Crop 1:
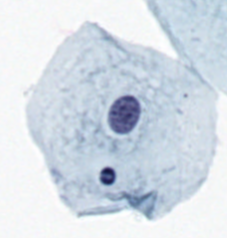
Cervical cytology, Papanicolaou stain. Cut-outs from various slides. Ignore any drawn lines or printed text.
Intermediate squamous cell(s). Category: normal cellular component.
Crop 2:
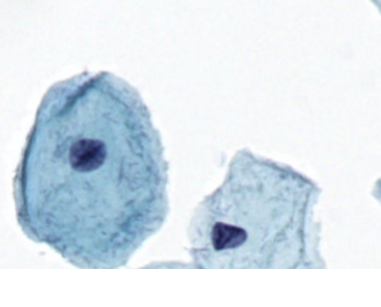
This shows intermediate squamous cell(s).
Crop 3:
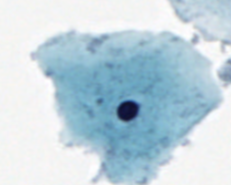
This shows superficial squamous cell(s).
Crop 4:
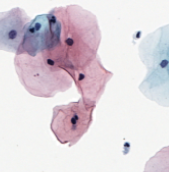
Read as superficial squamous cell(s).
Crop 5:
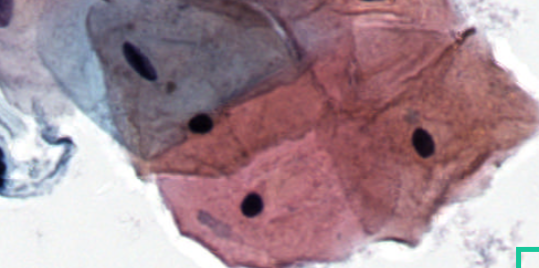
Seen here: superficial squamous cell(s) (category: normal cellular component).
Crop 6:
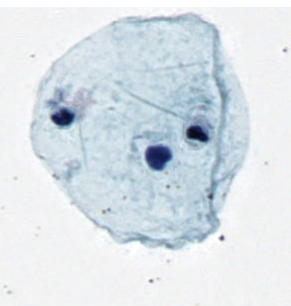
Seen here: intermediate squamous cell(s) (category: normal cellular component).